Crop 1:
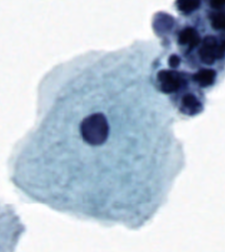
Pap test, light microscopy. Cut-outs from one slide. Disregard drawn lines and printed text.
{"finding": "intermediate squamous cell(s)", "category": "normal cellular component"}
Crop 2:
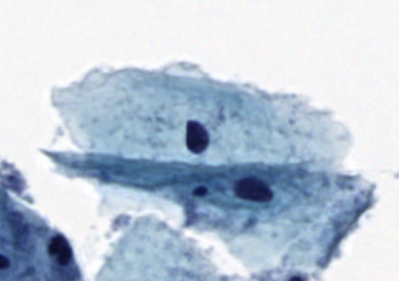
{"finding": "intermediate squamous cell(s)", "category": "normal cellular component"}
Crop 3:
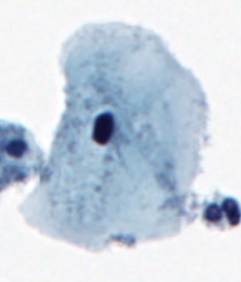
{"finding": "superficial squamous cell(s)", "category": "normal cellular component"}
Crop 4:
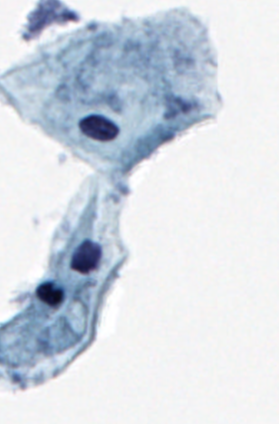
{"finding": "intermediate squamous cell(s)", "category": "normal cellular component"}
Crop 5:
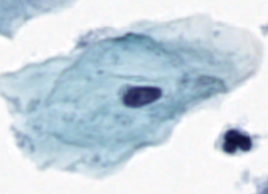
{"finding": "intermediate squamous cell(s)", "category": "normal cellular component"}